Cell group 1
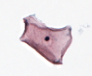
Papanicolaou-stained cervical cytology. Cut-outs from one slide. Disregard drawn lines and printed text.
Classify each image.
Interpretation: superficial squamous cell(s).
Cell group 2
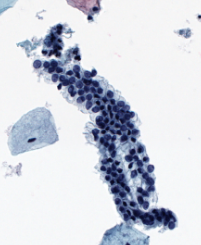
This shows endocervical glandular cell(s).
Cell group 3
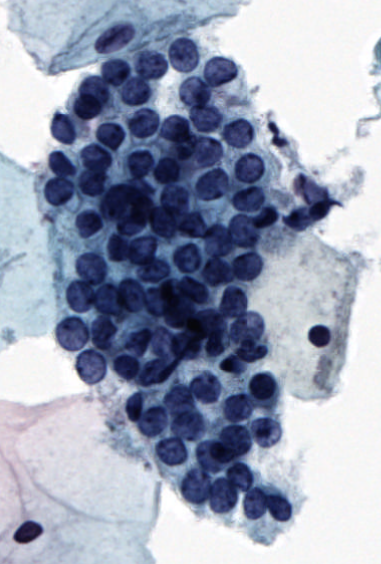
This shows endocervical glandular cell(s).